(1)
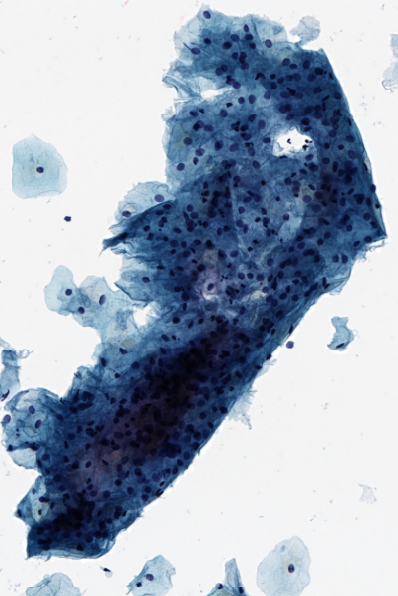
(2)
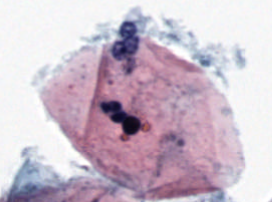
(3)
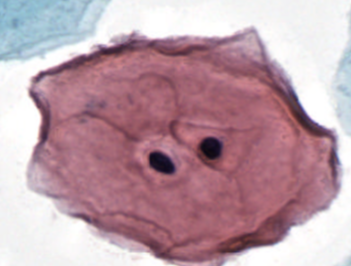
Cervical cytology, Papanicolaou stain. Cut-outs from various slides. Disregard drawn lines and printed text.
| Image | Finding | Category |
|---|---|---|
| 1 | intermediate squamous cell(s) | normal cellular component |
| 2 | superficial squamous cell(s) | normal cellular component |
| 3 | superficial squamous cell(s) | normal cellular component |